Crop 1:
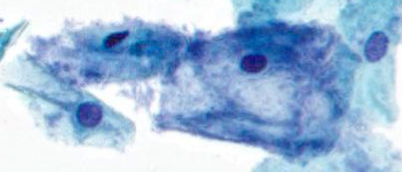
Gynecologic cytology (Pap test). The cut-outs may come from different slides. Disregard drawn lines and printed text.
The finding here is Gardnerella vaginalis (shift in flora suggestive of bacterial vaginosis).
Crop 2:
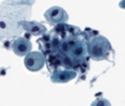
Squamous metaplasia. Category: non-neoplastic finding.
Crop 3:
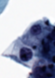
The finding here is low-grade squamous intraepithelial lesion (LSIL).
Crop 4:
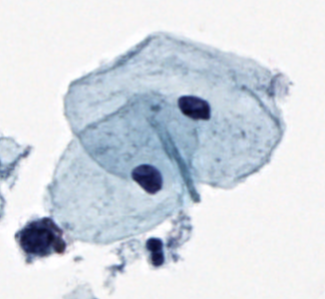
Superficial squamous cell(s). Category: normal cellular component.
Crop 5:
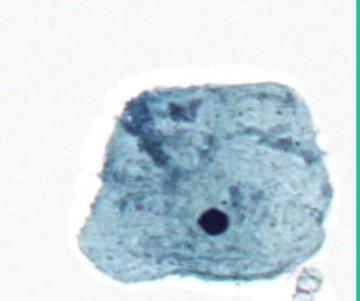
Read as superficial squamous cell(s).